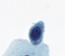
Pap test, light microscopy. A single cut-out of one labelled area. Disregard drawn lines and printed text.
Basal cell(s). Category: normal cellular component.